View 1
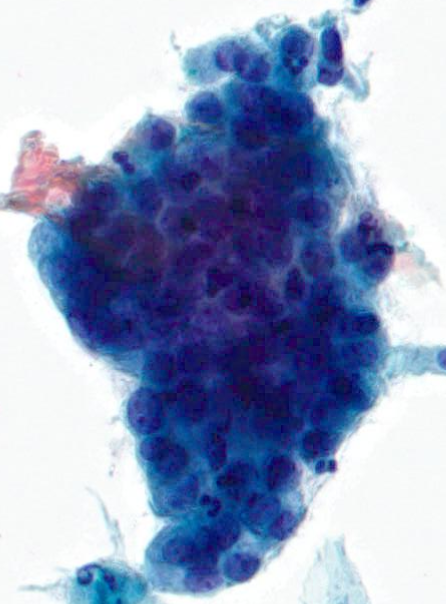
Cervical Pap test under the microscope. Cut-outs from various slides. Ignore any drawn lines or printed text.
Seen here: adenocarcinoma in situ (category: epithelial cell abnormality, glandular).
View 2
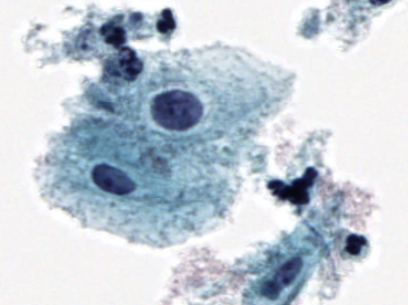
The finding here is intermediate squamous cell(s).
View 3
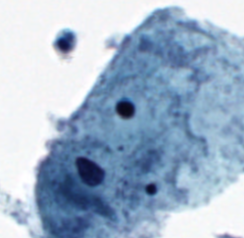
Gardnerella vaginalis.